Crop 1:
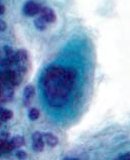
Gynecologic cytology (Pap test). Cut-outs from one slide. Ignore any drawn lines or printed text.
{"finding": "squamous cell carcinoma", "category": "epithelial cell abnormality, squamous"}
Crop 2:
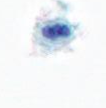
{"finding": "neutrophil(s)"}
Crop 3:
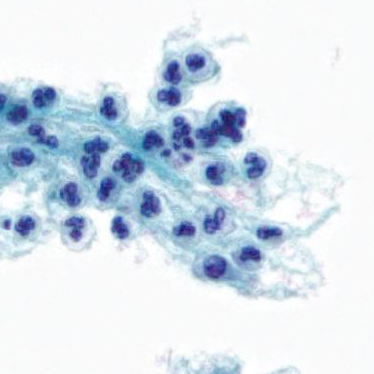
{"finding": "neutrophil(s)"}
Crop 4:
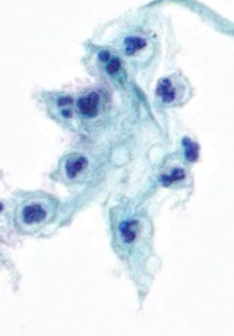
{"finding": "neutrophil(s)"}
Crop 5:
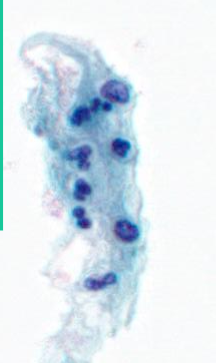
{"finding": "neutrophil(s)"}